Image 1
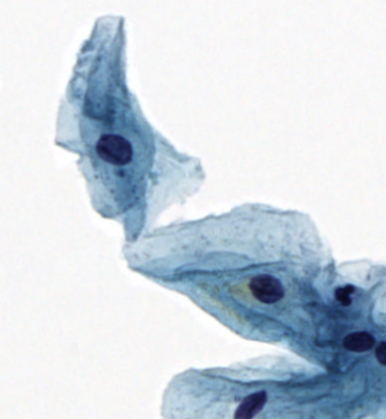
Cervical cytology, Papanicolaou stain.
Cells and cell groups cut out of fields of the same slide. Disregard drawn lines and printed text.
Intermediate squamous cell(s).
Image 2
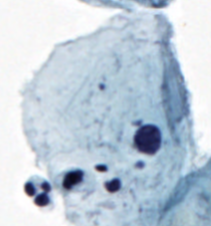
Interpretation: intermediate squamous cell(s).
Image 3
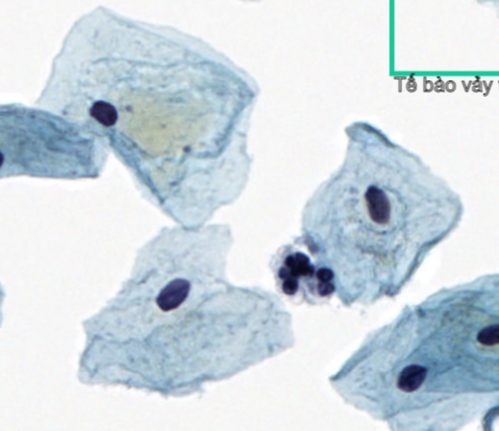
Seen here: intermediate squamous cell(s) (category: normal cellular component).
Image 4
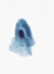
Interpretation: squamous metaplasia.
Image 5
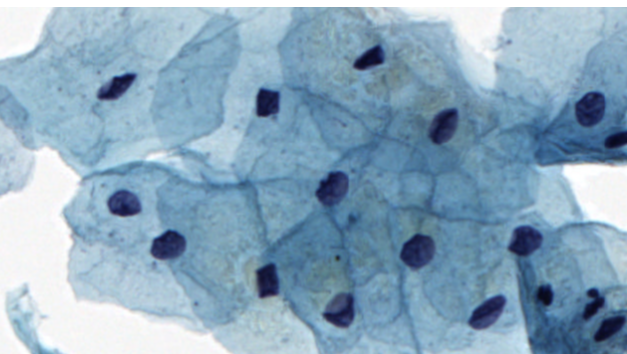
Interpretation: intermediate squamous cell(s).